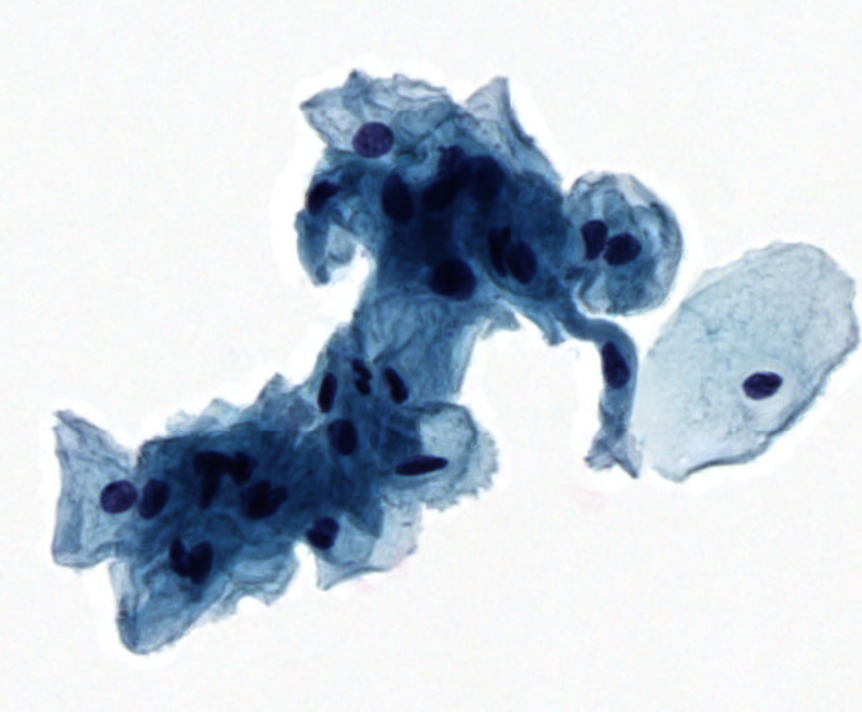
Gynecologic cytology (Pap test).
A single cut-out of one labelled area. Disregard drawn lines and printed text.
Finding: intermediate squamous cell(s)
Category: normal cellular component